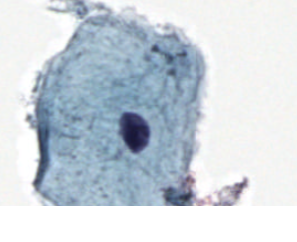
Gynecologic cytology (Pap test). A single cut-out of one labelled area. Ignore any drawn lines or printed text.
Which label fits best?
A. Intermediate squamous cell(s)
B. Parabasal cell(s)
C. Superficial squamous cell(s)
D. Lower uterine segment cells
A. Intermediate squamous cell(s)